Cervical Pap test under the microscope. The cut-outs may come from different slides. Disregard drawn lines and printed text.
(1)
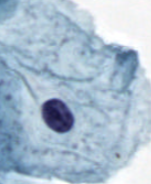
{"finding": "intermediate squamous cell(s)", "category": "normal cellular component"}
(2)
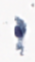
{"finding": "endocervical cell(s)", "category": "normal cellular component"}
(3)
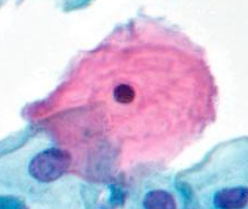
{"finding": "superficial squamous cell(s)", "category": "normal cellular component"}
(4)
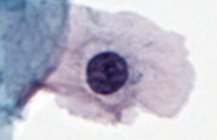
{"finding": "LSIL", "category": "epithelial cell abnormality, squamous"}
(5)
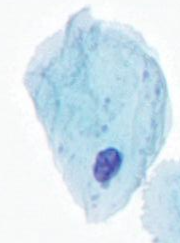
{"finding": "intermediate squamous cell(s)", "category": "normal cellular component"}